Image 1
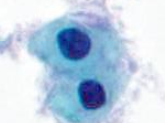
Cervical Pap test under the microscope.
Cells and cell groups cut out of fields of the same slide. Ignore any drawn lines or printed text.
Finding: HSIL
Category: epithelial cell abnormality, squamous
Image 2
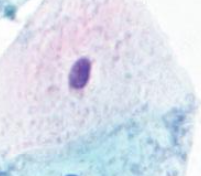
Finding: superficial squamous cell(s)
Category: normal cellular component
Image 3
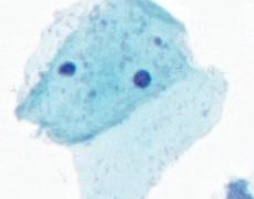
Finding: superficial squamous cell(s)
Category: normal cellular component
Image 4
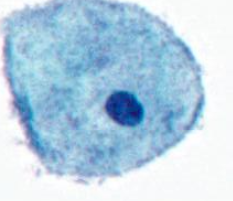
Finding: Gardnerella vaginalis (shift in flora suggestive of bacterial vaginosis)
Category: organism
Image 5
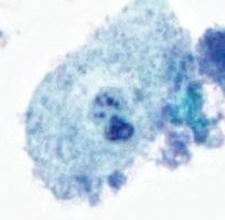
Finding: Gardnerella vaginalis (shift in flora suggestive of bacterial vaginosis)
Category: organism